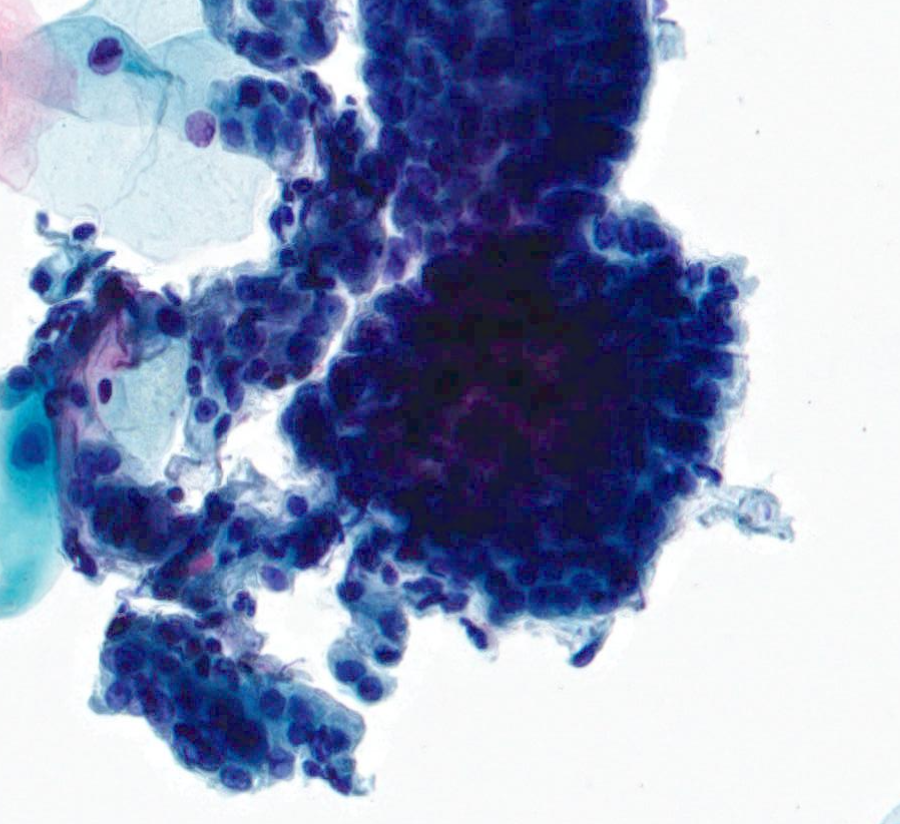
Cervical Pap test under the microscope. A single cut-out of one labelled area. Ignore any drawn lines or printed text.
The finding here is endocervical glandular cell(s).